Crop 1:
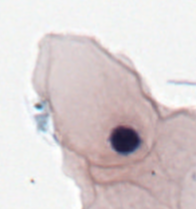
Cervical cytology, Papanicolaou stain.
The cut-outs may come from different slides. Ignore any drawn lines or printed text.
The finding here is superficial squamous cell(s).
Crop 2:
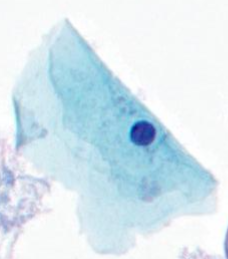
Intermediate squamous cell(s).
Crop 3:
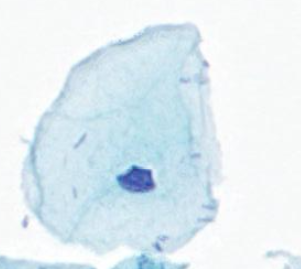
The finding here is intermediate squamous cell(s).